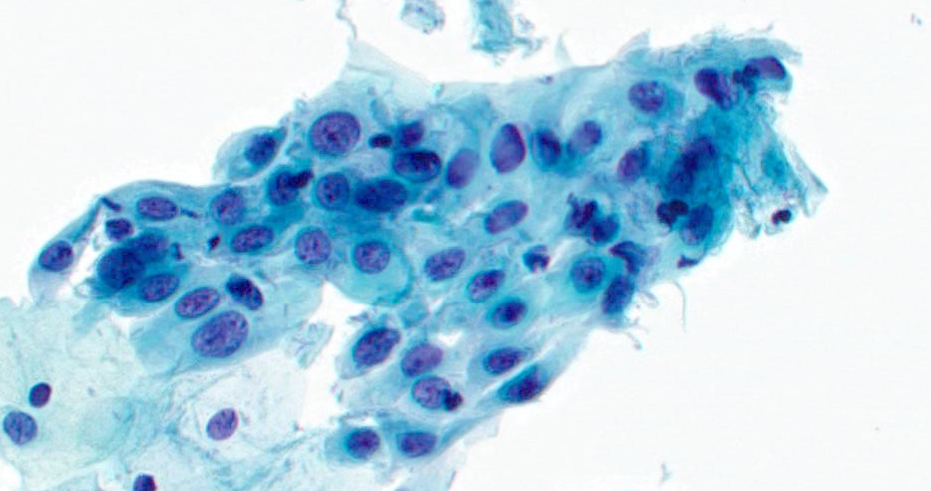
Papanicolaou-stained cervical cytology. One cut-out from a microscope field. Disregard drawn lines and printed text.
This shows squamous metaplasia.